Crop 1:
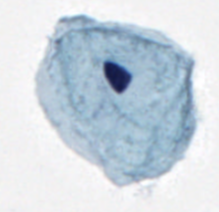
Papanicolaou-stained cervical cytology.
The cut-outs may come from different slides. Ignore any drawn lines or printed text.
The finding here is intermediate squamous cell(s).
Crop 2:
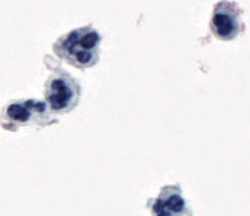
Polymorphonuclear neutrophil(s).
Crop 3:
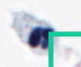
Interpretation: polymorphonuclear neutrophil(s).
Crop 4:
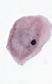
Seen here: superficial squamous cell(s) (category: normal cellular component).
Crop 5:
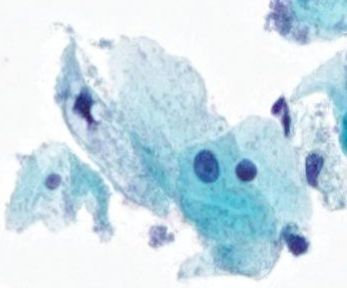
Seen here: intermediate squamous cell(s) (category: normal cellular component).
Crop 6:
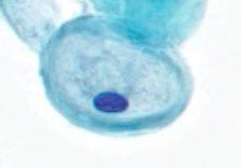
The finding here is intermediate squamous cell(s).
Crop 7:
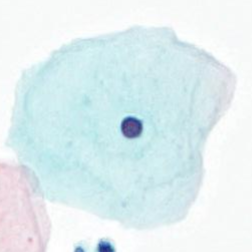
The finding here is superficial squamous cell(s).
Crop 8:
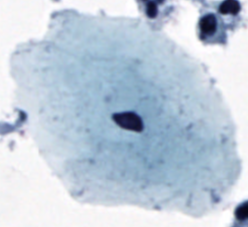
Superficial squamous cell(s).